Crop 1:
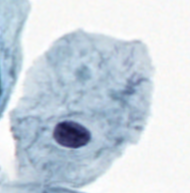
Gynecologic cytology (Pap test).
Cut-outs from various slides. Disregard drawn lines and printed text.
Interpretation: intermediate squamous cell(s).
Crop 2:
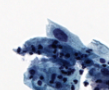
The finding here is LSIL.
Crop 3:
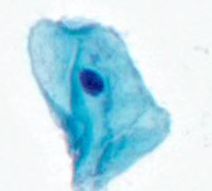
Intermediate squamous cell(s). Category: normal cellular component.
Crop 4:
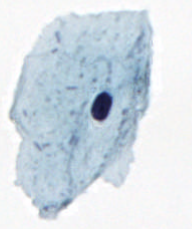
Interpretation: superficial squamous cell(s).
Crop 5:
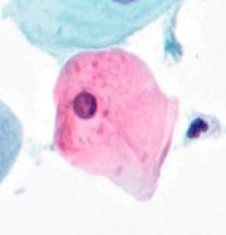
Superficial squamous cell(s). Category: normal cellular component.
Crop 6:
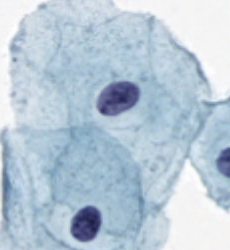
Seen here: intermediate squamous cell(s) (category: normal cellular component).
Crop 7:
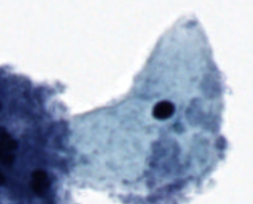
Read as Gardnerella vaginalis.
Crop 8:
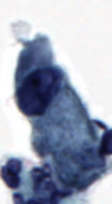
Endocervical glandular cell(s). Category: normal cellular component.